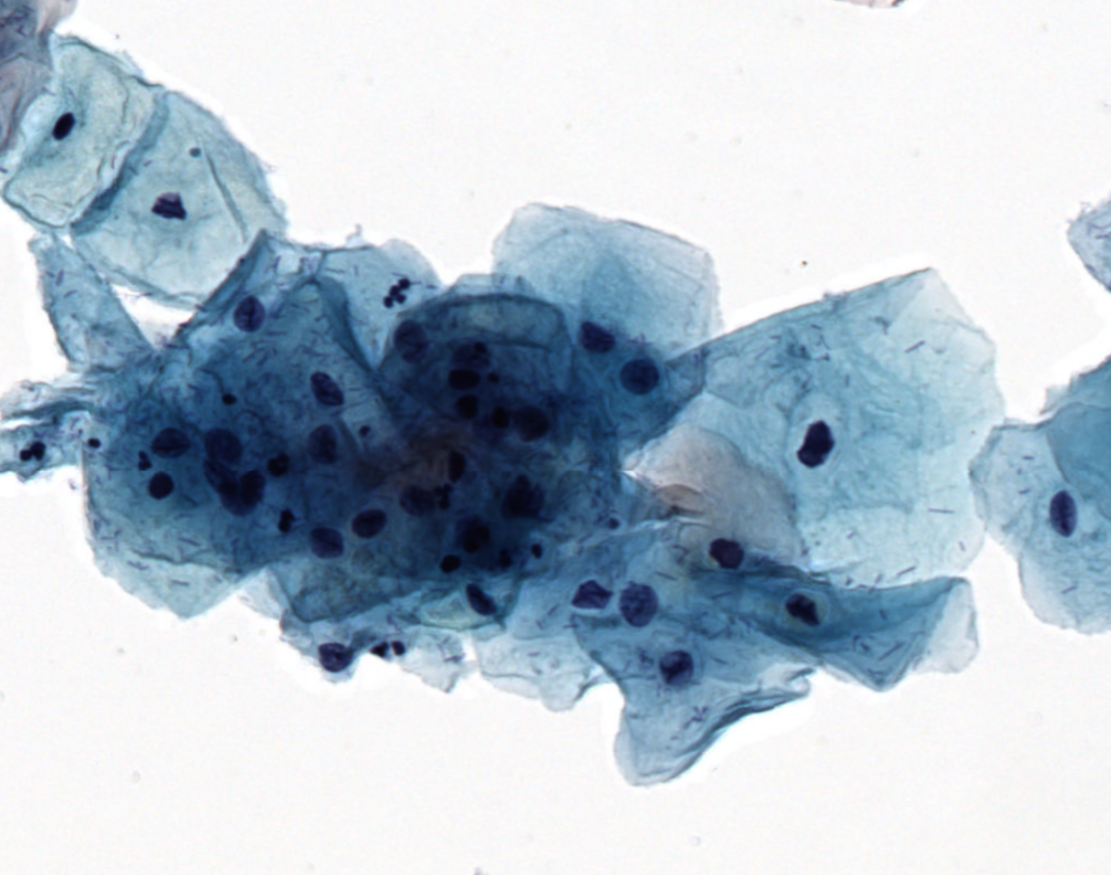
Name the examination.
Pap test, light microscopy.
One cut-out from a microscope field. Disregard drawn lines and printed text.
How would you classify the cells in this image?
This shows intermediate squamous cell(s).